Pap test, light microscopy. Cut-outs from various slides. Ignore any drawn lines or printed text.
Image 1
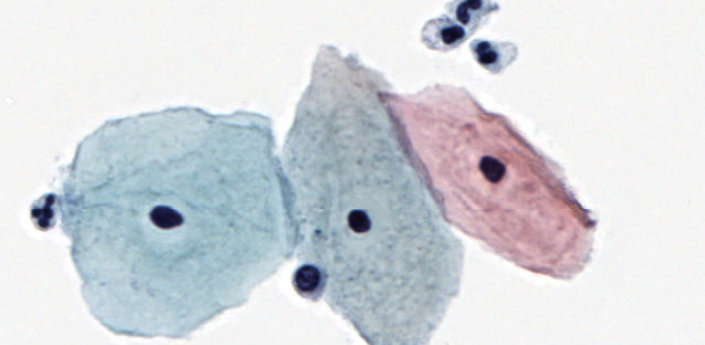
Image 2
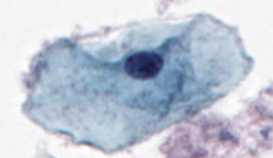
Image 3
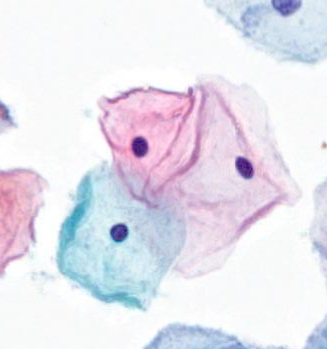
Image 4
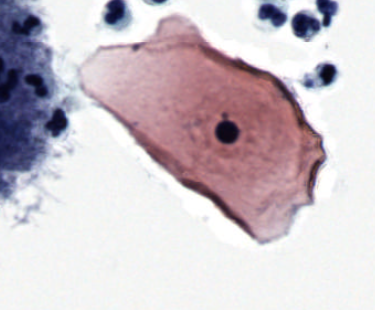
{"image_1": "superficial squamous cell(s)", "image_2": "intermediate squamous cell(s)", "image_3": "superficial squamous cell(s)", "image_4": "superficial squamous cell(s)"}